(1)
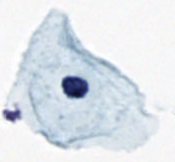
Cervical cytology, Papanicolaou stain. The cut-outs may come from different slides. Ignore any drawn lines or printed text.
Interpretation: intermediate squamous cell(s).
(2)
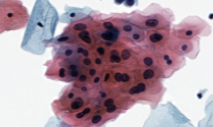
LSIL. Category: epithelial cell abnormality, squamous.
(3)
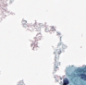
Seen here: Candida spp. (category: organism).
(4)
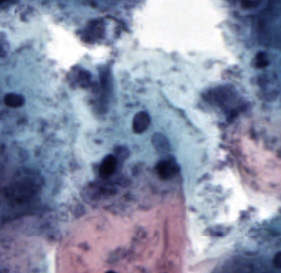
This shows Trichomonas vaginalis.
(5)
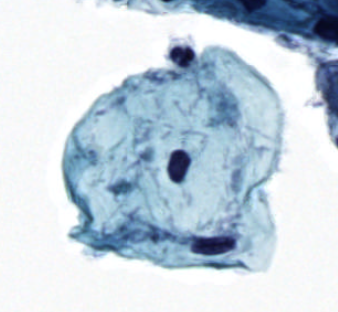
The finding here is superficial squamous cell(s).
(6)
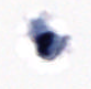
The finding here is polymorphonuclear neutrophil(s).